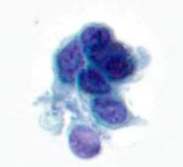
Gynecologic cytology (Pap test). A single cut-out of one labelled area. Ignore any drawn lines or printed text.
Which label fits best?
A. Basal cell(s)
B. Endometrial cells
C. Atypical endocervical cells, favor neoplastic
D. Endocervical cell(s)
B. Endometrial cells